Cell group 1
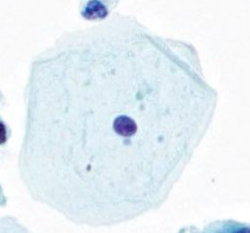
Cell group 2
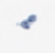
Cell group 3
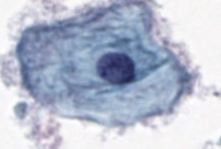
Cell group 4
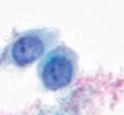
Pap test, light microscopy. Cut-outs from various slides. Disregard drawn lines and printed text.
Cell group 1: superficial squamous cell(s)
Cell group 2: Trichomonas vaginalis
Cell group 3: intermediate squamous cell(s)
Cell group 4: high-grade squamous intraepithelial lesion (HSIL)